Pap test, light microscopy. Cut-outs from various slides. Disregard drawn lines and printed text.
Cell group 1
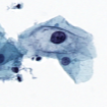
The finding here is atypical squamous cells of undetermined significance (ASC-US).
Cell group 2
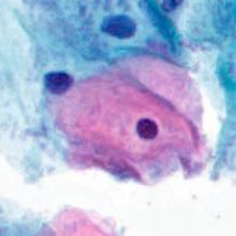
This shows superficial squamous cell(s).
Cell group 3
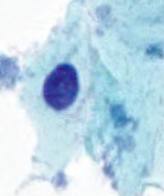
This shows low-grade squamous intraepithelial lesion (LSIL).
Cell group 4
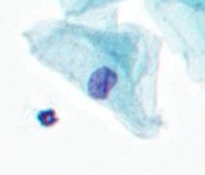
This shows intermediate squamous cell(s).
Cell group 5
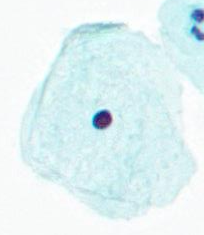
Read as superficial squamous cell(s).
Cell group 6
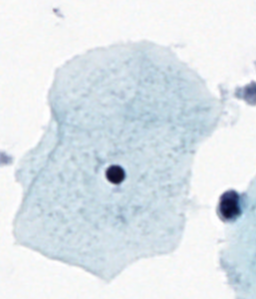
Superficial squamous cell(s).